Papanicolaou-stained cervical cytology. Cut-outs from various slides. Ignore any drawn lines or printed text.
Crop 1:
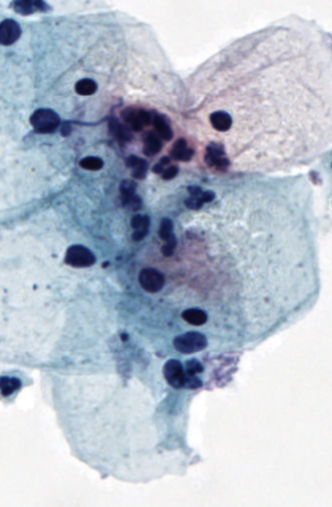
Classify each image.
Superficial squamous cell(s).
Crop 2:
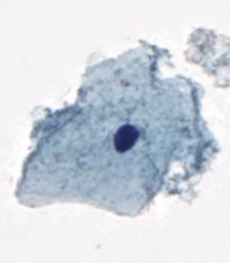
Seen here: intermediate squamous cell(s) (category: normal cellular component).
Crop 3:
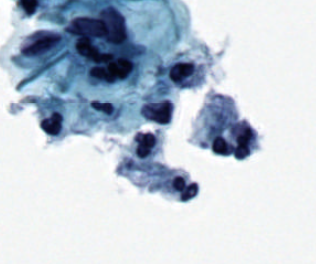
The finding here is neutrophil(s).
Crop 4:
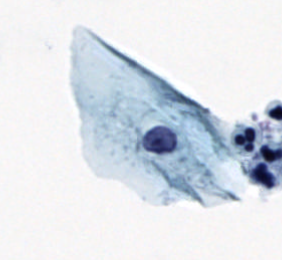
Intermediate squamous cell(s).
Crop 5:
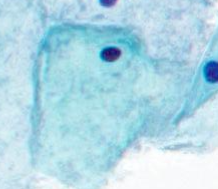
Seen here: superficial squamous cell(s) (category: normal cellular component).
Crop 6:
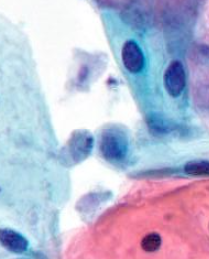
The finding here is Trichomonas vaginalis.
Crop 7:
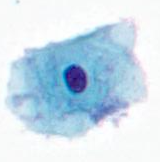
Read as intermediate squamous cell(s).
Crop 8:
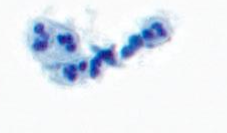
Neutrophil(s).